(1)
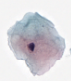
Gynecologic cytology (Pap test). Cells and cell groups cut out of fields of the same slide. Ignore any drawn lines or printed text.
Superficial squamous cell(s). Category: normal cellular component.
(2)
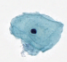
Interpretation: intermediate squamous cell(s).
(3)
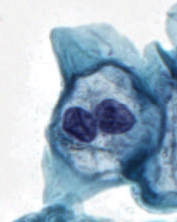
Interpretation: low-grade squamous intraepithelial lesion (LSIL).
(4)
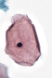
Interpretation: superficial squamous cell(s).
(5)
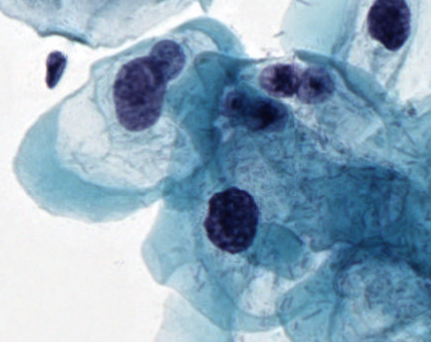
Interpretation: low-grade squamous intraepithelial lesion (LSIL).
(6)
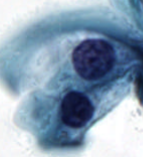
The finding here is low-grade squamous intraepithelial lesion (LSIL).
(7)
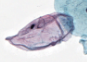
This shows superficial squamous cell(s).
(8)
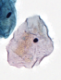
Seen here: superficial squamous cell(s) (category: normal cellular component).